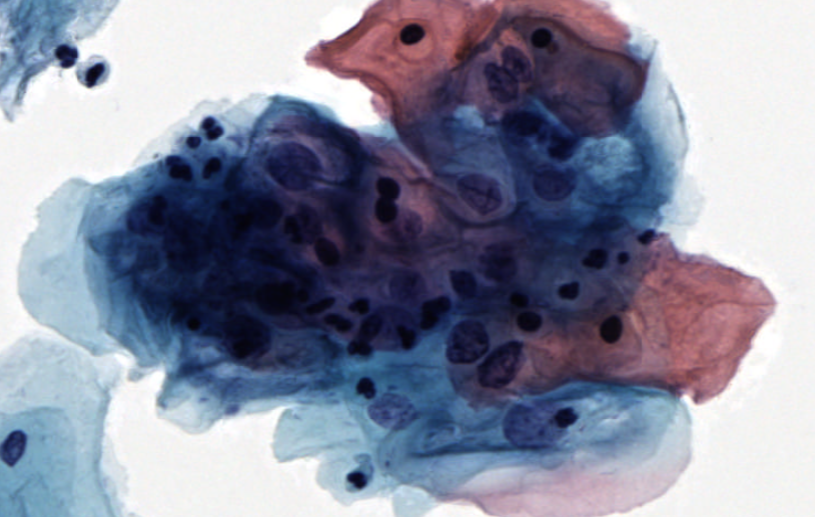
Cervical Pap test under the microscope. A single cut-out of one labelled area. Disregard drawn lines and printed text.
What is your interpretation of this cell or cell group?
Read as low-grade squamous intraepithelial lesion (LSIL).